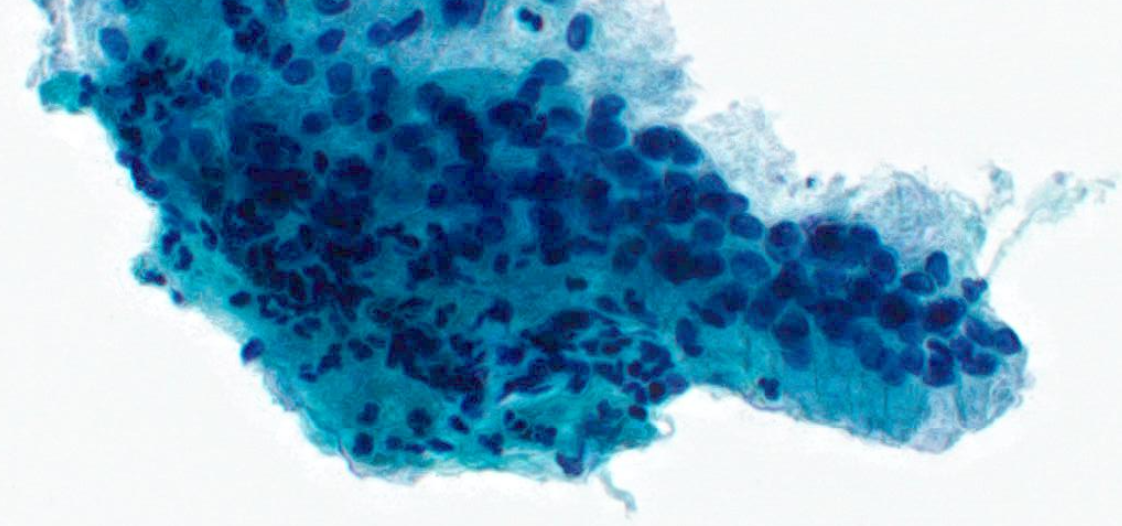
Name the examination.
Papanicolaou-stained cervical cytology.
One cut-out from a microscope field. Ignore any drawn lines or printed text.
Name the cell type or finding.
Endocervical cell(s). Category: normal cellular component.